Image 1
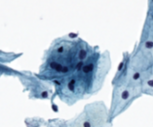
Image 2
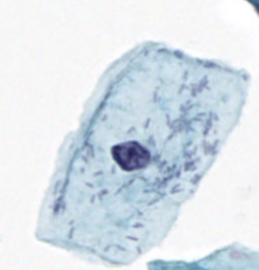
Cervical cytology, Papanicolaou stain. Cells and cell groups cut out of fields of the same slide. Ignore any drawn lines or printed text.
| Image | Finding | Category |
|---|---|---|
| 1 | intermediate squamous cell(s) | normal cellular component |
| 2 | intermediate squamous cell(s) | normal cellular component |